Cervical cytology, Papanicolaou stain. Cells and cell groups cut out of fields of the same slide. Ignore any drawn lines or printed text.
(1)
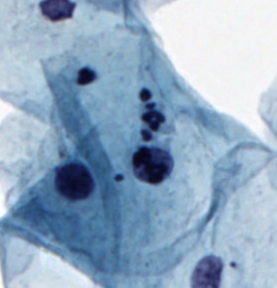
Interpretation: intermediate squamous cell(s).
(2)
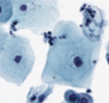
Seen here: intermediate squamous cell(s) (category: normal cellular component).
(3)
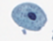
This shows squamous metaplasia.
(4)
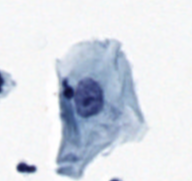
The finding here is intermediate squamous cell(s).